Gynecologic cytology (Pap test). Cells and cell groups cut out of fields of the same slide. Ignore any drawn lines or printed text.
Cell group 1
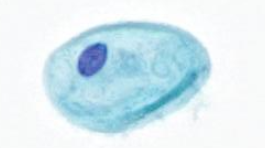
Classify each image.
This shows intermediate squamous cell(s).
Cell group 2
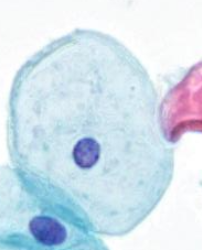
Interpretation: intermediate squamous cell(s).
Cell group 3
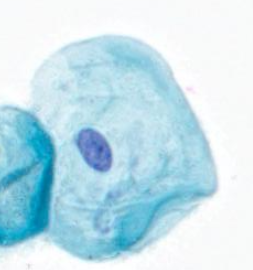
Seen here: intermediate squamous cell(s) (category: normal cellular component).
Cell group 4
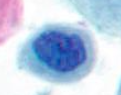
High-grade squamous intraepithelial lesion (HSIL). Category: epithelial cell abnormality, squamous.
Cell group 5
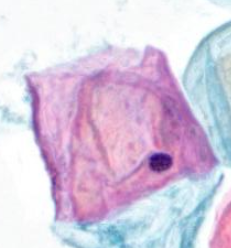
Seen here: superficial squamous cell(s) (category: normal cellular component).